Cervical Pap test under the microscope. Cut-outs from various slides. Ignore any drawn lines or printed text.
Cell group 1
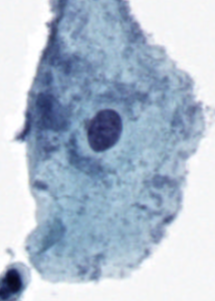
{"finding": "intermediate squamous cell(s)", "category": "normal cellular component"}
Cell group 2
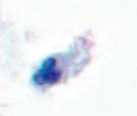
{"finding": "neutrophil(s)"}
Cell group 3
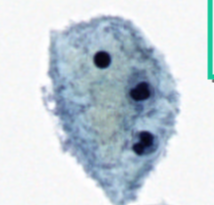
{"finding": "superficial squamous cell(s)", "category": "normal cellular component"}
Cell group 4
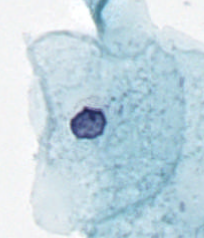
{"finding": "intermediate squamous cell(s)", "category": "normal cellular component"}
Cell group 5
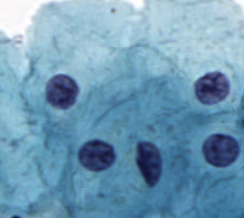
{"finding": "intermediate squamous cell(s)", "category": "normal cellular component"}
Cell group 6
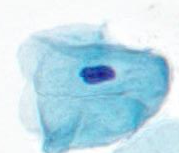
{"finding": "intermediate squamous cell(s)", "category": "normal cellular component"}
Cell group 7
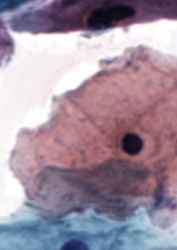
{"finding": "superficial squamous cell(s)", "category": "normal cellular component"}
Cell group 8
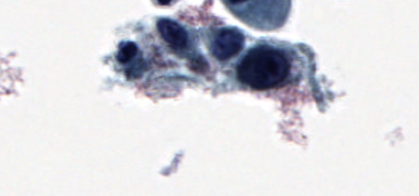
{"finding": "adenocarcinoma, NOS", "category": "epithelial cell abnormality, glandular"}